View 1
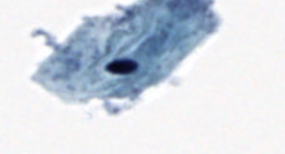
Papanicolaou-stained cervical cytology.
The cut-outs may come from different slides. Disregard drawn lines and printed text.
{"finding": "superficial squamous cell(s)", "category": "normal cellular component"}
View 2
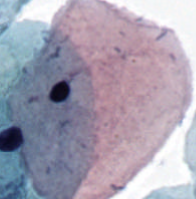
{"finding": "superficial squamous cell(s)", "category": "normal cellular component"}